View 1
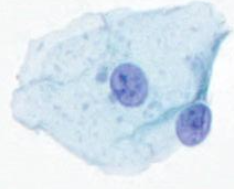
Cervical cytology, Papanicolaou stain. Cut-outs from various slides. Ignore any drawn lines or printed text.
Seen here: intermediate squamous cell(s) (category: normal cellular component).
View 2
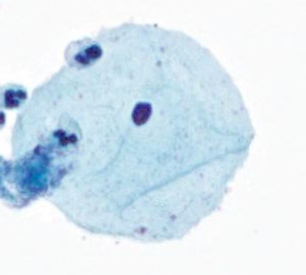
Seen here: superficial squamous cell(s) (category: normal cellular component).
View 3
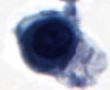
Read as basal cell(s).
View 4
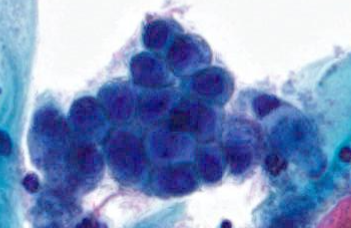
Seen here: endocervical glandular cell(s) (category: normal cellular component).
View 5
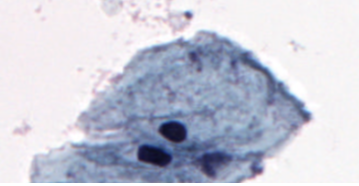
Interpretation: superficial squamous cell(s).
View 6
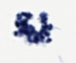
Neutrophil(s).
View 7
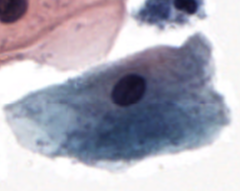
This shows superficial squamous cell(s).
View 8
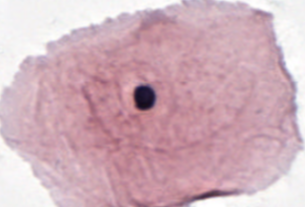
The finding here is superficial squamous cell(s).